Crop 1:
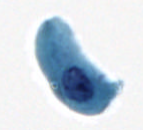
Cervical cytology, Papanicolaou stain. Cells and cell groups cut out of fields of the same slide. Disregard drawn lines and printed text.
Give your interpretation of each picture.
Seen here: parabasal cell(s) (category: normal cellular component).
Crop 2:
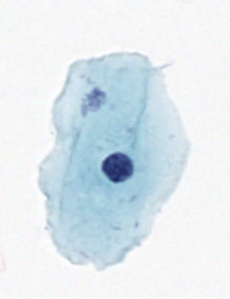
Seen here: superficial squamous cell(s) (category: normal cellular component).
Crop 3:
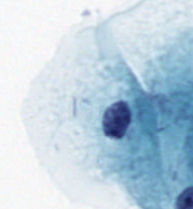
Intermediate squamous cell(s). Category: normal cellular component.
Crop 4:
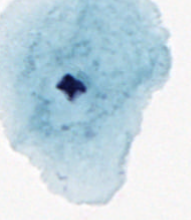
Seen here: superficial squamous cell(s) (category: normal cellular component).
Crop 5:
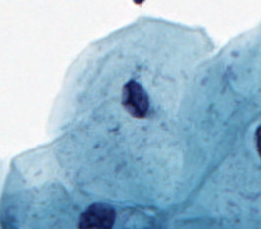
Interpretation: intermediate squamous cell(s).